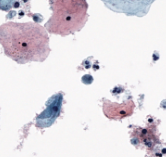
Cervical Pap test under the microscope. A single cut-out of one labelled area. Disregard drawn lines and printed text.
Read as Trichomonas vaginalis.